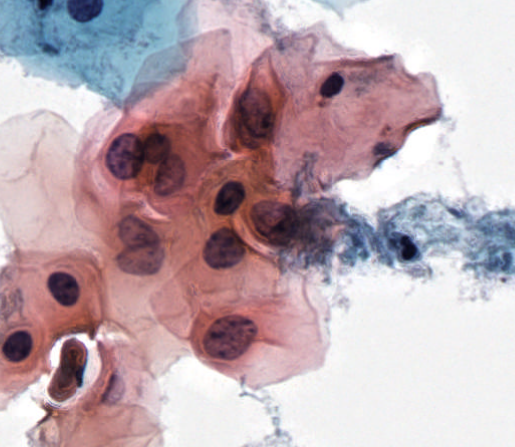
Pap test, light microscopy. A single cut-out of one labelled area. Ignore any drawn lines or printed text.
The finding here is ASC-US.